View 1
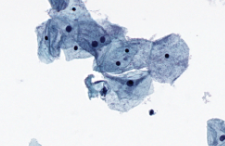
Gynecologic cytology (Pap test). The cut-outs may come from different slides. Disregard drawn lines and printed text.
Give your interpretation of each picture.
Read as shift in flora suggestive of bacterial vaginosis.
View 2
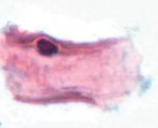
Superficial squamous cell(s).
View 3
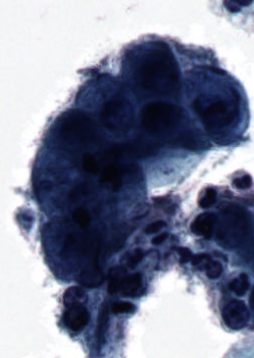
Endocervical cells with repair.
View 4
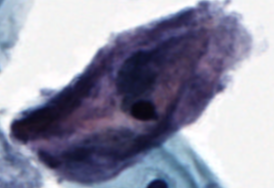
Interpretation: shift in flora suggestive of bacterial vaginosis.